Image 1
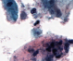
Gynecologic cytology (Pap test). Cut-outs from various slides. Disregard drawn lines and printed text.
The finding here is Trichomonas vaginalis.
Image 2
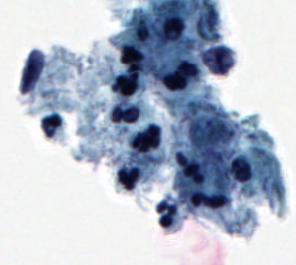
Read as polymorphonuclear neutrophil(s).
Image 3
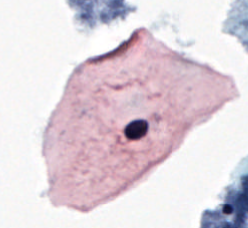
This shows superficial squamous cell(s).
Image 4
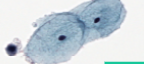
Seen here: superficial squamous cell(s) (category: normal cellular component).
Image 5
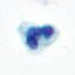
Interpretation: polymorphonuclear neutrophil(s).
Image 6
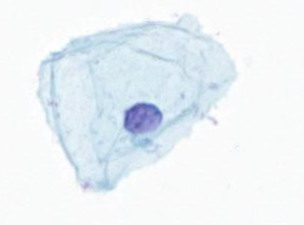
This shows intermediate squamous cell(s).